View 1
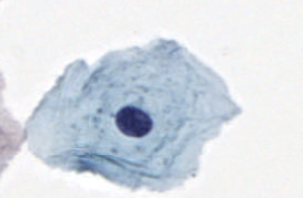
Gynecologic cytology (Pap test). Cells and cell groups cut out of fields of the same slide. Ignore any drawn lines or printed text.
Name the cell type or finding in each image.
Intermediate squamous cell(s). Category: normal cellular component.
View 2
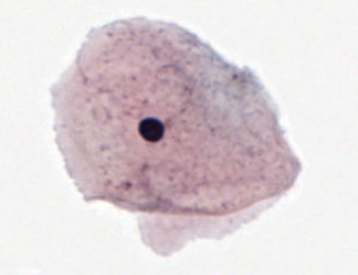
This shows superficial squamous cell(s).
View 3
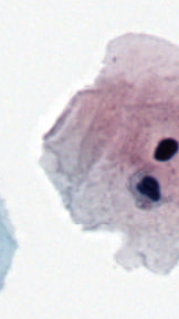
The finding here is superficial squamous cell(s).
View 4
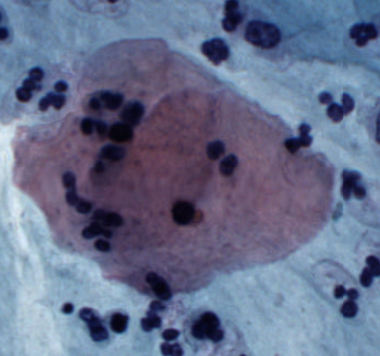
The finding here is superficial squamous cell(s).
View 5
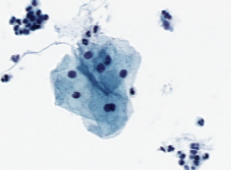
Intermediate squamous cell(s). Category: normal cellular component.
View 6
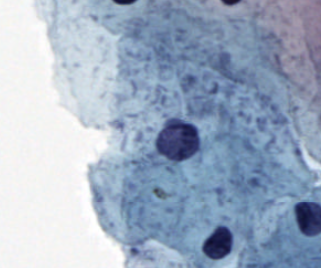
Intermediate squamous cell(s).